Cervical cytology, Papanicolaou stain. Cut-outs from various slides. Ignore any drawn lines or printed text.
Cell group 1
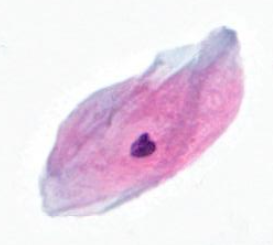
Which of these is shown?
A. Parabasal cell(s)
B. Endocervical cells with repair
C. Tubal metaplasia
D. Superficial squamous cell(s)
D. Superficial squamous cell(s)
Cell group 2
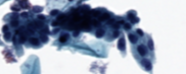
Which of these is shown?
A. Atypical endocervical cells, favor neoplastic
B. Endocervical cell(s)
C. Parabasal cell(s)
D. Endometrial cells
B. Endocervical cell(s)